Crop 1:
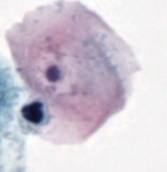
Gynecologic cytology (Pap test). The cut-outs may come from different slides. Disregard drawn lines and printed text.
Seen here: superficial squamous cell(s) (category: normal cellular component).
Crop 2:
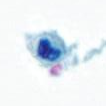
The finding here is polymorphonuclear neutrophil(s).
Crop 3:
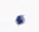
Polymorphonuclear neutrophil(s).
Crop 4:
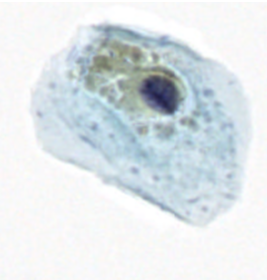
Seen here: intermediate squamous cell(s) (category: normal cellular component).
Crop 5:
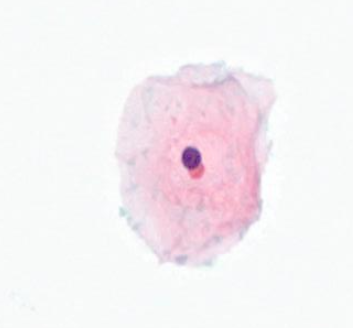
This shows superficial squamous cell(s).